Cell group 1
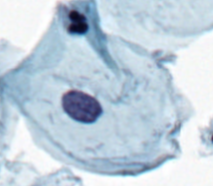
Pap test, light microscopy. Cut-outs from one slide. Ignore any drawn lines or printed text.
Finding: intermediate squamous cell(s)
Category: normal cellular component
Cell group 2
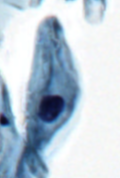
Finding: superficial squamous cell(s)
Category: normal cellular component
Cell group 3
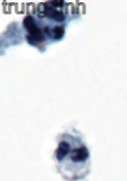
Finding: polymorphonuclear neutrophil(s)
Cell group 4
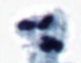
Finding: polymorphonuclear neutrophil(s)
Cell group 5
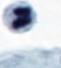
Finding: polymorphonuclear neutrophil(s)